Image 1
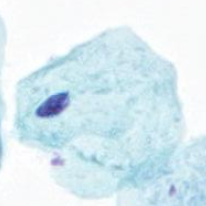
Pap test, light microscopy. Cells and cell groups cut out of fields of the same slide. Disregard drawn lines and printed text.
{"finding": "superficial squamous cell(s)", "category": "normal cellular component"}
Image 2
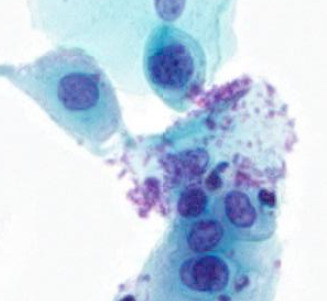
{"finding": "HSIL", "category": "epithelial cell abnormality, squamous"}
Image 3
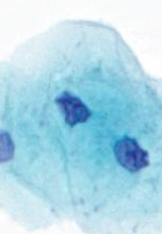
{"finding": "superficial squamous cell(s)", "category": "normal cellular component"}